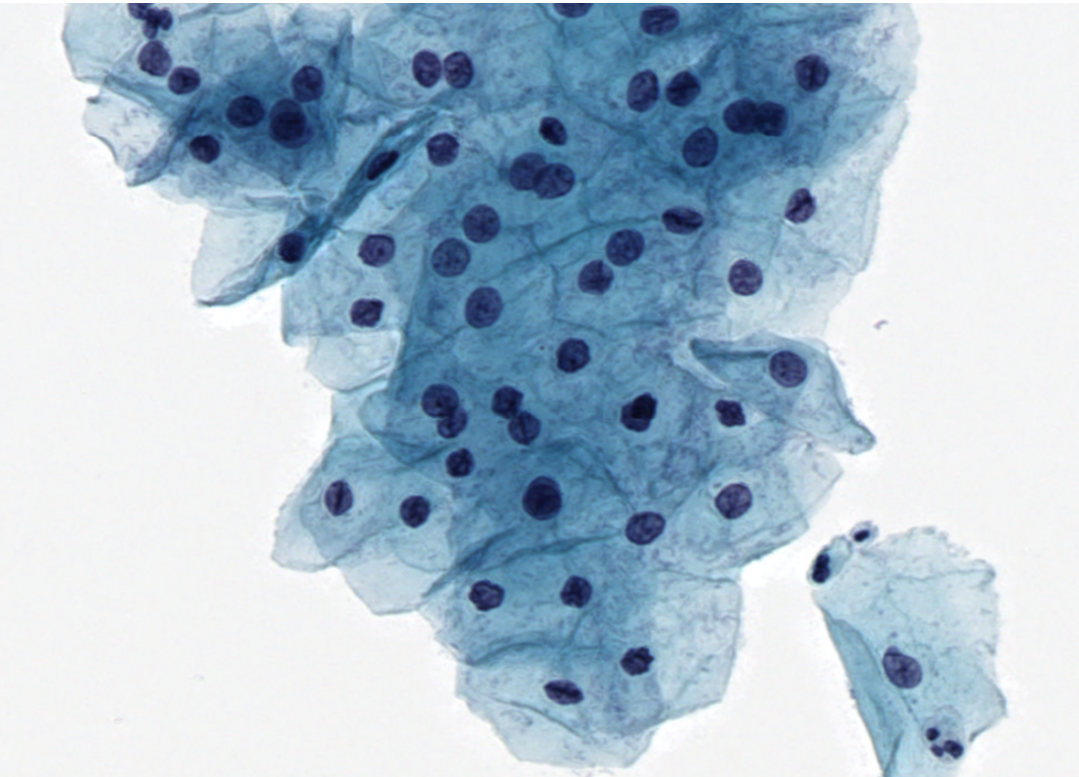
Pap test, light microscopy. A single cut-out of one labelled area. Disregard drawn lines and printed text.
Finding: intermediate squamous cell(s)
Category: normal cellular component